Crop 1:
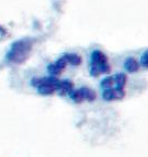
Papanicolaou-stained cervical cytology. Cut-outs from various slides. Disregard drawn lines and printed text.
{"finding": "neutrophil(s)"}
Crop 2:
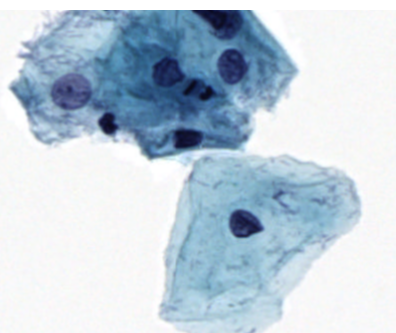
{"finding": "intermediate squamous cell(s)", "category": "normal cellular component"}
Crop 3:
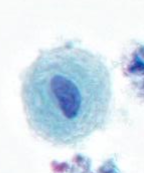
{"finding": "parabasal cell(s)", "category": "normal cellular component"}
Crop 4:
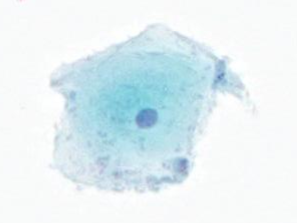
{"finding": "intermediate squamous cell(s)", "category": "normal cellular component"}
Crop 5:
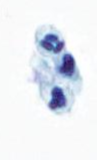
{"finding": "neutrophil(s)"}
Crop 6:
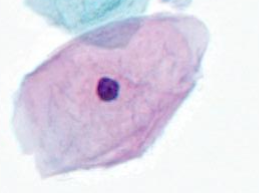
{"finding": "superficial squamous cell(s)", "category": "normal cellular component"}